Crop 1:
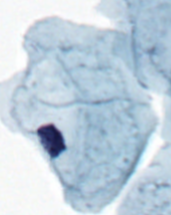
Cervical Pap test under the microscope.
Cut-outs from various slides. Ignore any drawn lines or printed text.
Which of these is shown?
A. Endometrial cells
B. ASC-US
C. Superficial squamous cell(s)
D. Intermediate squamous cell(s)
D. Intermediate squamous cell(s)
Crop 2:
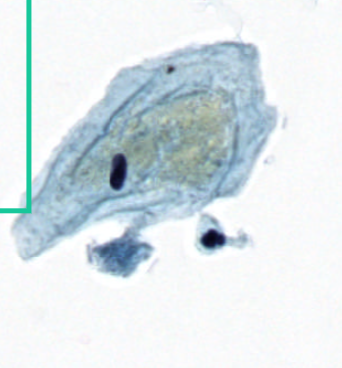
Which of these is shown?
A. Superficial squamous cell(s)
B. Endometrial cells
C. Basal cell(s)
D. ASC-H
A. Superficial squamous cell(s)
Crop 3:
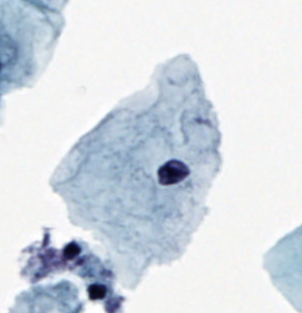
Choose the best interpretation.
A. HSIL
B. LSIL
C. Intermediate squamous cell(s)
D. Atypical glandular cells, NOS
C. Intermediate squamous cell(s)